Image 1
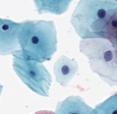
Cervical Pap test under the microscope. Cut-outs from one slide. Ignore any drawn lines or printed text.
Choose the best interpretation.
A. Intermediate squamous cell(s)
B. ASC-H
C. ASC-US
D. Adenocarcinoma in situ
A. Intermediate squamous cell(s)
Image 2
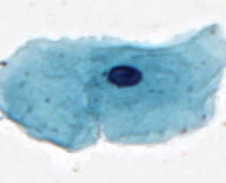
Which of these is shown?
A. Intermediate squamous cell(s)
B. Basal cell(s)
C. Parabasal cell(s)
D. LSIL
A. Intermediate squamous cell(s)